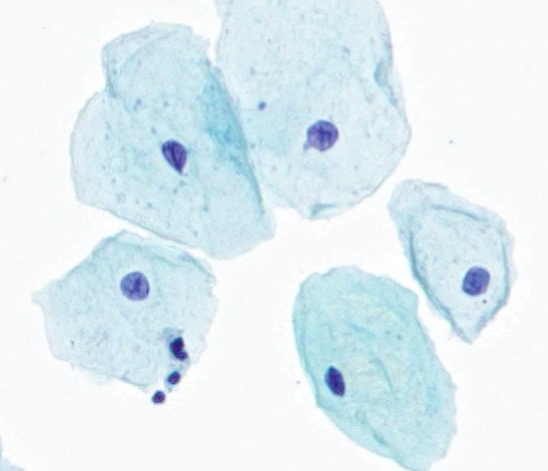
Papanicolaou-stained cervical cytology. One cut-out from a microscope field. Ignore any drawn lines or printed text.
Finding: intermediate squamous cell(s)
Category: normal cellular component